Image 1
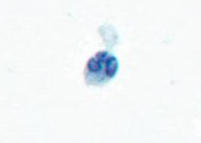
Cervical Pap test under the microscope.
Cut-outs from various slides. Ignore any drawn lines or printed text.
Polymorphonuclear neutrophil(s).
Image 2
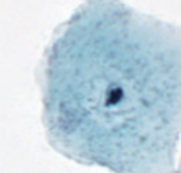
Interpretation: superficial squamous cell(s).
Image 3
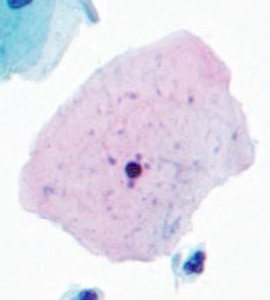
Read as superficial squamous cell(s).
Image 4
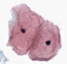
The finding here is superficial squamous cell(s).